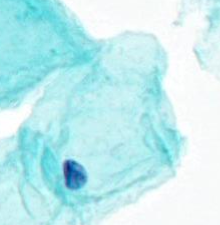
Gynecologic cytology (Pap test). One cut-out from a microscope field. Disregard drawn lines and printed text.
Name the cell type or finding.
Intermediate squamous cell(s). Category: normal cellular component.